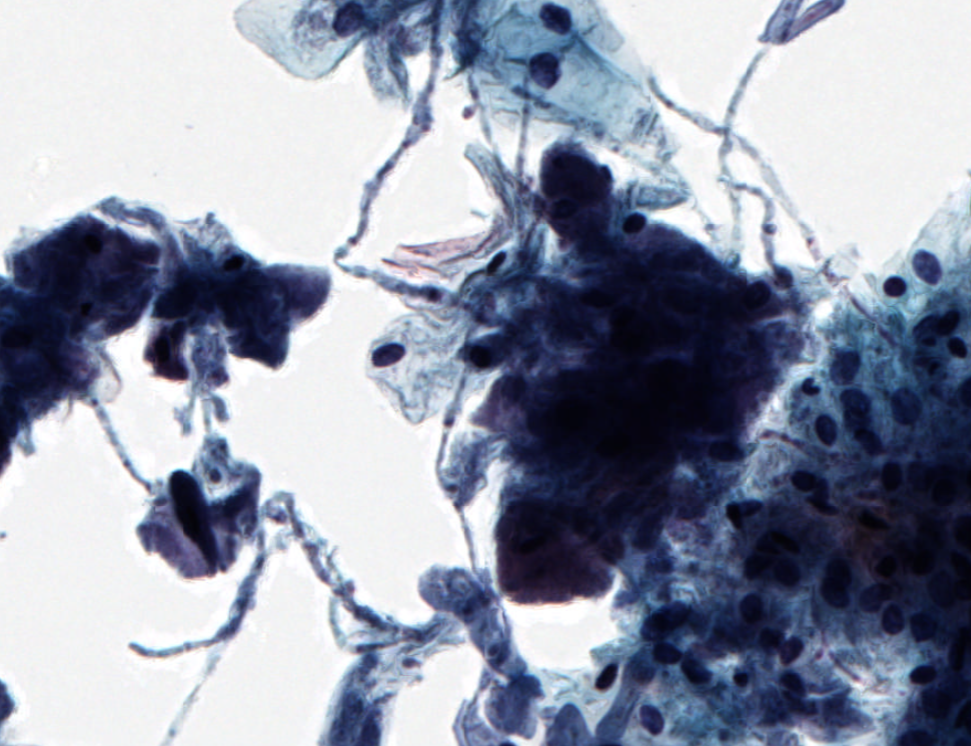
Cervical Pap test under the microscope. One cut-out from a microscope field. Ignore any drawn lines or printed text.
Finding: Candida spp.
Category: organism